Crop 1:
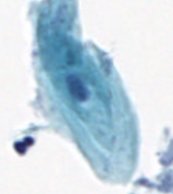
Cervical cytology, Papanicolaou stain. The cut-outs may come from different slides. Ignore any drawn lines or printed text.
Finding: superficial squamous cell(s)
Category: normal cellular component
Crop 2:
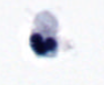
Finding: polymorphonuclear neutrophil(s)